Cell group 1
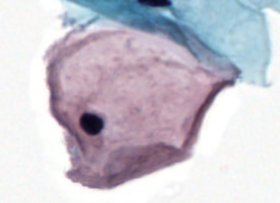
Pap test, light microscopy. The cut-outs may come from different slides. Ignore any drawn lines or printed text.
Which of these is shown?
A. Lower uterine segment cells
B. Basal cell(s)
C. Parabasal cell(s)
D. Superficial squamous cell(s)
D. Superficial squamous cell(s)
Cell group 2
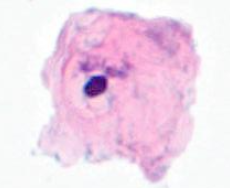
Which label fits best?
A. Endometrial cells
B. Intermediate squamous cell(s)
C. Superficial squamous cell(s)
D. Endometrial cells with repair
C. Superficial squamous cell(s)